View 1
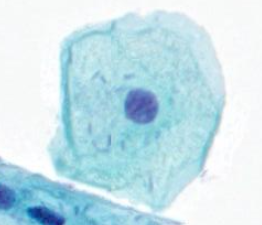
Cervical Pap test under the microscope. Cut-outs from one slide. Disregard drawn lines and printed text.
Interpretation: intermediate squamous cell(s).
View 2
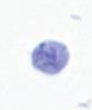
Interpretation: lymphocyte(s).
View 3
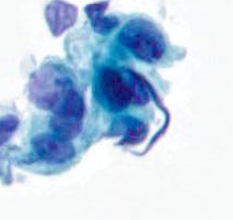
Interpretation: squamous metaplasia.